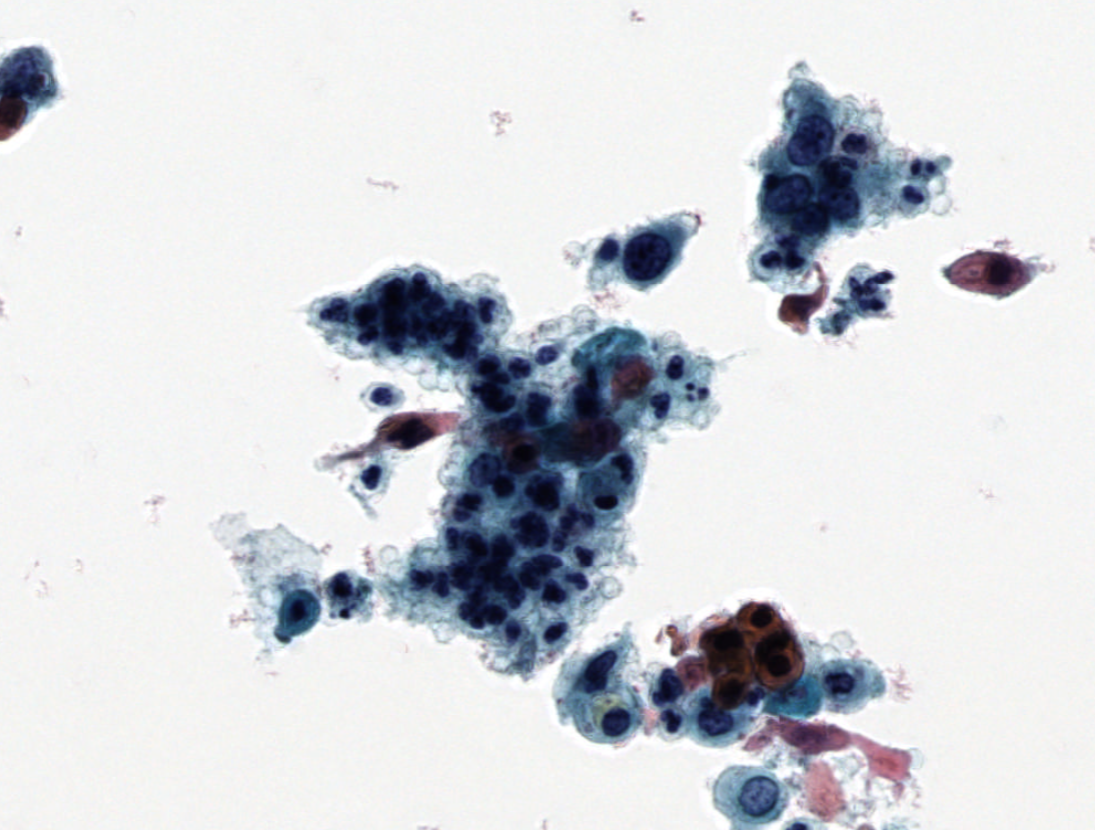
Cervical cytology, Papanicolaou stain.
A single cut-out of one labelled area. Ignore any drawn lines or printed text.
Finding: squamous cell carcinoma (SCC)
Category: epithelial cell abnormality, squamous